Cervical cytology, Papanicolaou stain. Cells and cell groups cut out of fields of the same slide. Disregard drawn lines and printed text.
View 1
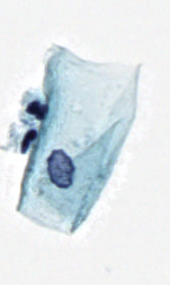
Finding: intermediate squamous cell(s)
Category: normal cellular component
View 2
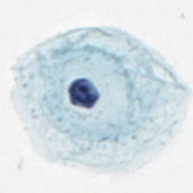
Finding: intermediate squamous cell(s)
Category: normal cellular component
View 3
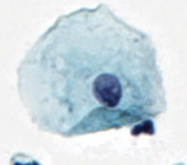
Finding: intermediate squamous cell(s)
Category: normal cellular component
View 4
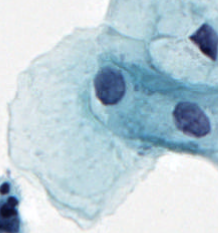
Finding: intermediate squamous cell(s)
Category: normal cellular component
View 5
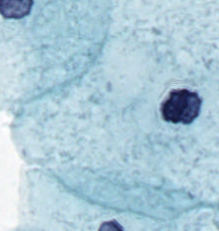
Finding: intermediate squamous cell(s)
Category: normal cellular component
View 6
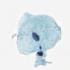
Finding: intermediate squamous cell(s)
Category: normal cellular component
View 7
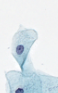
Finding: intermediate squamous cell(s)
Category: normal cellular component
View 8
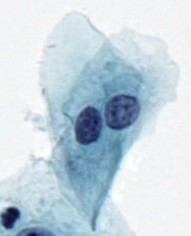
Finding: intermediate squamous cell(s)
Category: normal cellular component